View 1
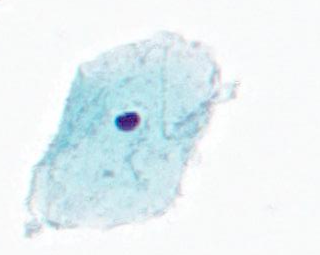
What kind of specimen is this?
Cervical cytology, Papanicolaou stain.
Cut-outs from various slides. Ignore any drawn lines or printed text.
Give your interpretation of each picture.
Intermediate squamous cell(s).
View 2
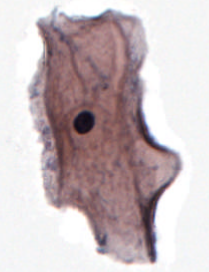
Read as superficial squamous cell(s).
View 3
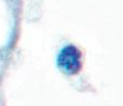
Polymorphonuclear neutrophil(s).
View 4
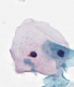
Superficial squamous cell(s).